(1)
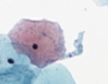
Cervical Pap test under the microscope.
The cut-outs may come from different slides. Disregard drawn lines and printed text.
This shows superficial squamous cell(s).
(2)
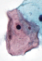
This shows superficial squamous cell(s).
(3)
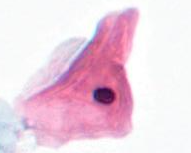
Interpretation: superficial squamous cell(s).
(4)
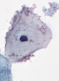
This shows superficial squamous cell(s).
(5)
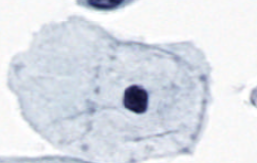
Seen here: superficial squamous cell(s) (category: normal cellular component).
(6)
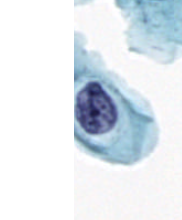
Atypical squamous cells of undetermined significance (ASC-US). Category: epithelial cell abnormality, squamous.